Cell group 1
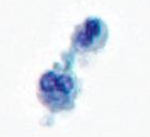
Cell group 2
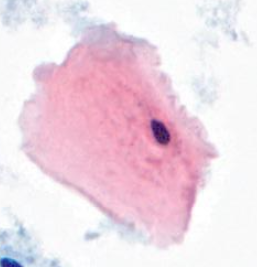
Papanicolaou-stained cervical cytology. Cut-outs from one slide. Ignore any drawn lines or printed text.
{"cell_group_1": "neutrophil(s)", "cell_group_2": "superficial squamous cell(s)"}